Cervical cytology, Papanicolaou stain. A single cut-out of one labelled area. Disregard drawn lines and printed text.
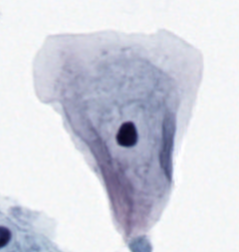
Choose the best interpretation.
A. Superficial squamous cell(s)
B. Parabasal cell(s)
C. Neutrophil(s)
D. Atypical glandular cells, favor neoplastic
A. Superficial squamous cell(s)